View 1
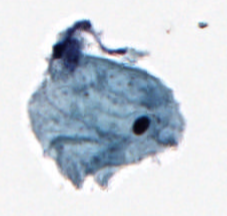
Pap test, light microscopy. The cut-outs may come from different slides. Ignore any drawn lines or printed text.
The finding here is intermediate squamous cell(s).
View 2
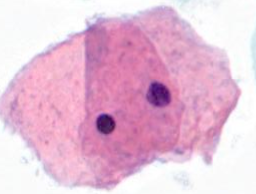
The finding here is superficial squamous cell(s).
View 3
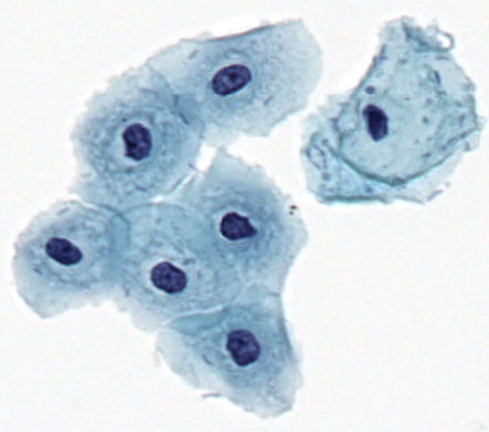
Seen here: intermediate squamous cell(s) (category: normal cellular component).
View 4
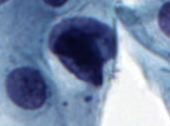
Atypical squamous cells, cannot exclude HSIL (ASC-H). Category: epithelial cell abnormality, squamous.